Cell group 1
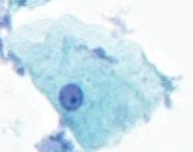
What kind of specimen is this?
Cervical Pap test under the microscope.
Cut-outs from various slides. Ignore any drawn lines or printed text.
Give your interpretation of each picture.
Interpretation: intermediate squamous cell(s).
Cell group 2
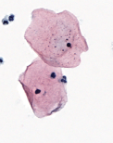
Interpretation: superficial squamous cell(s).